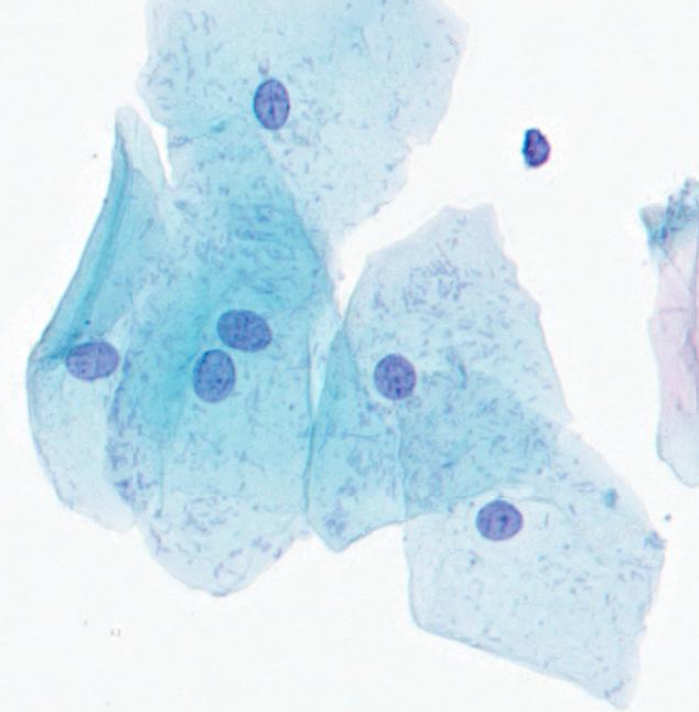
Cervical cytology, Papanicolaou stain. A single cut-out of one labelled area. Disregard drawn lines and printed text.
{"finding": "intermediate squamous cell(s)", "category": "normal cellular component"}